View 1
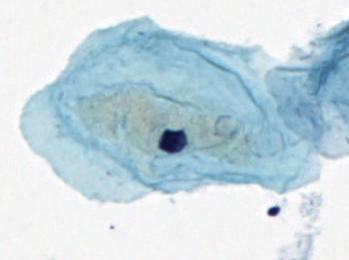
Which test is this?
Pap test, light microscopy.
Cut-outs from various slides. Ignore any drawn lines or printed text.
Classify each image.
The finding here is intermediate squamous cell(s).
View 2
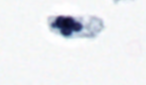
This shows polymorphonuclear neutrophil(s).
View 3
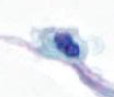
This shows polymorphonuclear neutrophil(s).
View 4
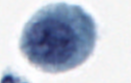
This shows parabasal cell(s).